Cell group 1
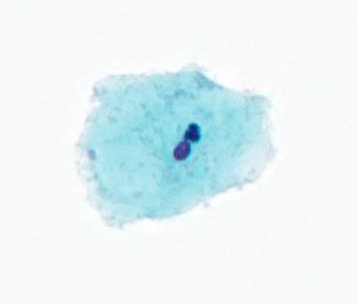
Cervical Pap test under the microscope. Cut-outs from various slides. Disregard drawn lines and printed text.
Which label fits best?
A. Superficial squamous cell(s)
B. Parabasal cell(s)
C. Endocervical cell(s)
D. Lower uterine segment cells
A. Superficial squamous cell(s)
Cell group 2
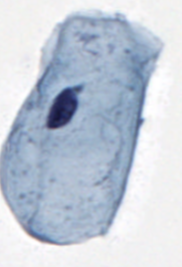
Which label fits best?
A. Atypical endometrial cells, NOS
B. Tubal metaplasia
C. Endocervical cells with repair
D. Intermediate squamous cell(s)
D. Intermediate squamous cell(s)
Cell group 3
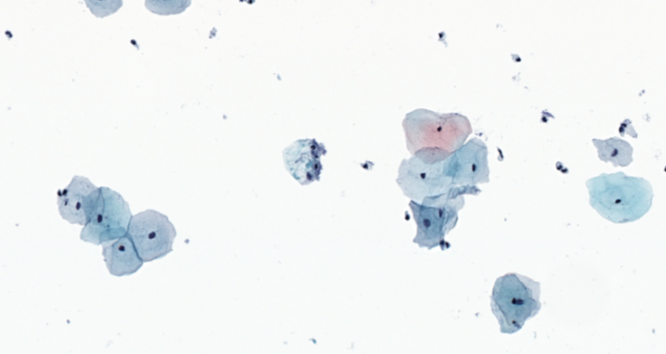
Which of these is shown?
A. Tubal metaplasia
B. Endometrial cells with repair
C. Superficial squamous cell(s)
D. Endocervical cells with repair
C. Superficial squamous cell(s)